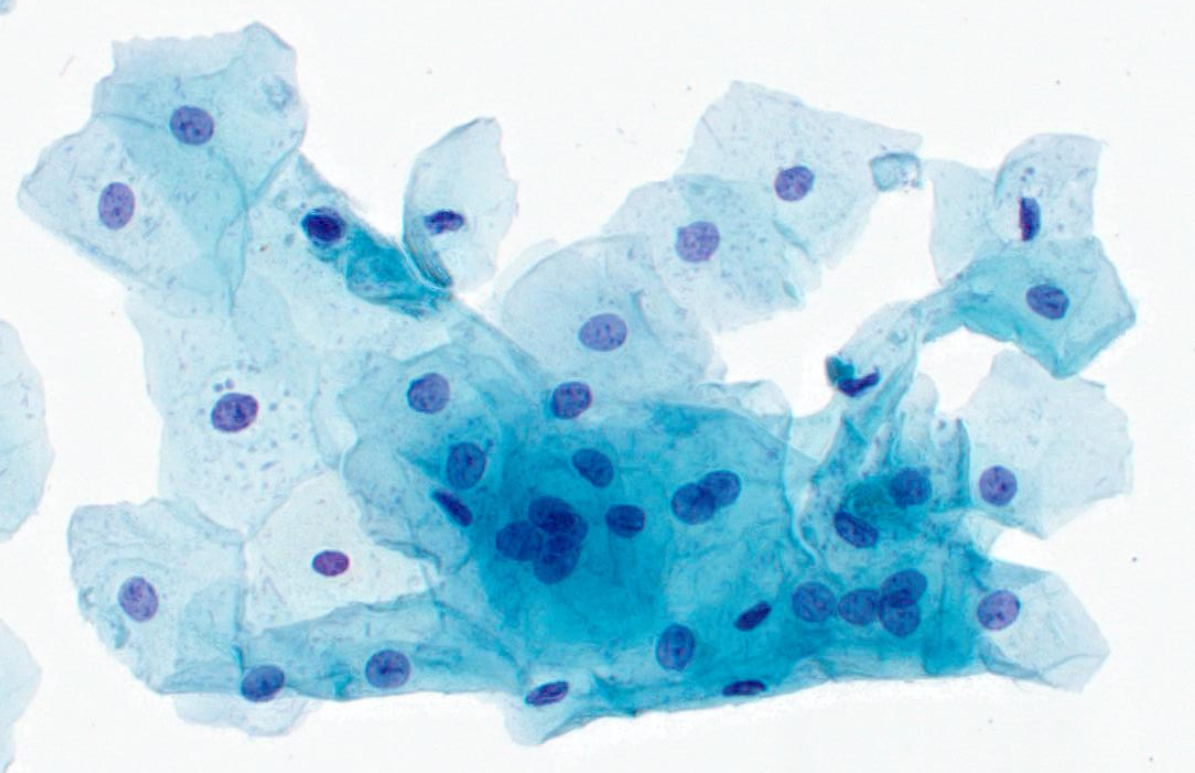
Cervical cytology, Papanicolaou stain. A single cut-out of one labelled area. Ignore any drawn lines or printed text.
Finding: intermediate squamous cell(s)
Category: normal cellular component